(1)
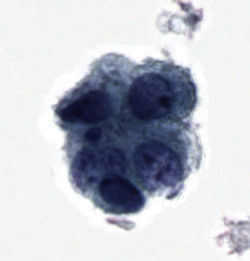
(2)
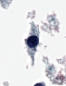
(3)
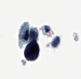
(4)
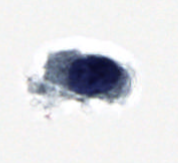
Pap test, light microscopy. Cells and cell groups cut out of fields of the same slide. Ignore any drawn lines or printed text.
Image 1: high-grade squamous intraepithelial lesion (HSIL)
Image 2: low-grade squamous intraepithelial lesion (LSIL)
Image 3: high-grade squamous intraepithelial lesion (HSIL)
Image 4: high-grade squamous intraepithelial lesion (HSIL)